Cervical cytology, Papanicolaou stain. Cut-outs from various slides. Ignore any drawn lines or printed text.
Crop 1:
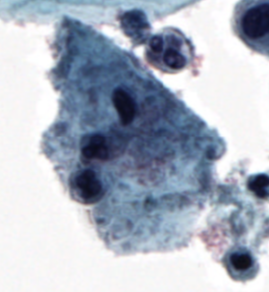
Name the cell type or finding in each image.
Superficial squamous cell(s).
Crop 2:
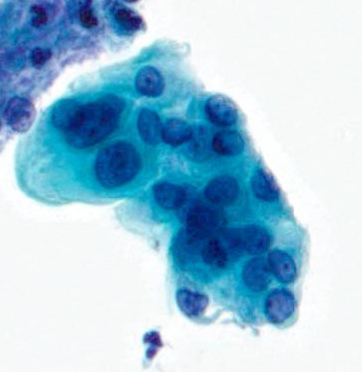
This shows ASC-H.
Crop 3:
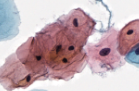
Superficial squamous cell(s).
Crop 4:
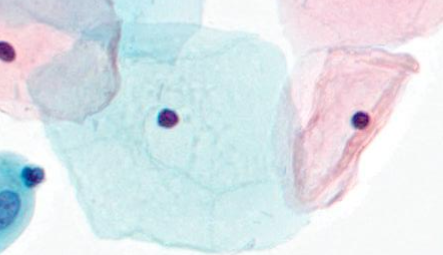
The finding here is superficial squamous cell(s).
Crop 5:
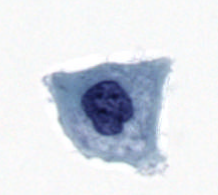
Interpretation: LSIL.
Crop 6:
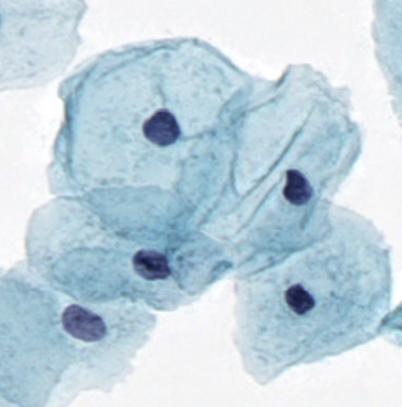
This shows intermediate squamous cell(s).